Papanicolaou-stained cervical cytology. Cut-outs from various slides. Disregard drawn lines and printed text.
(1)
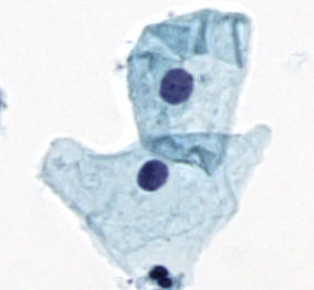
This shows intermediate squamous cell(s).
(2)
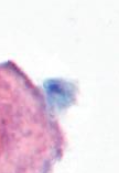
Read as Trichomonas vaginalis.
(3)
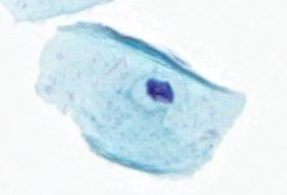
Interpretation: intermediate squamous cell(s).
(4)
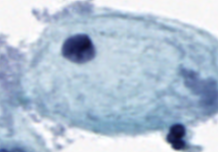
Intermediate squamous cell(s).
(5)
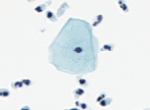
Intermediate squamous cell(s). Category: normal cellular component.
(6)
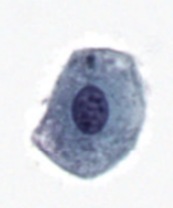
Seen here: parabasal cell(s) (category: normal cellular component).